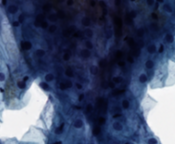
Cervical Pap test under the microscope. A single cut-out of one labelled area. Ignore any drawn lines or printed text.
Seen here: intermediate squamous cell(s) (category: normal cellular component).